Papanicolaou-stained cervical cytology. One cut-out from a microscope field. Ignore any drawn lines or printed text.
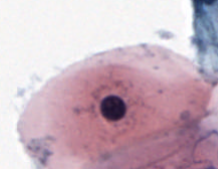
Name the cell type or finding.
Interpretation: superficial squamous cell(s).